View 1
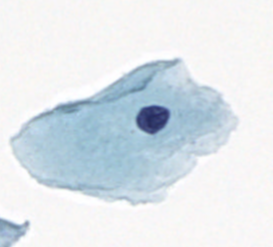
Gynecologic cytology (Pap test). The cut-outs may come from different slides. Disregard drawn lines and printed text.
Finding: intermediate squamous cell(s)
Category: normal cellular component
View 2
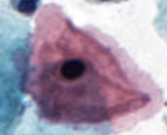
Finding: superficial squamous cell(s)
Category: normal cellular component
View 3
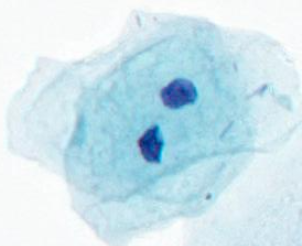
Finding: superficial squamous cell(s)
Category: normal cellular component
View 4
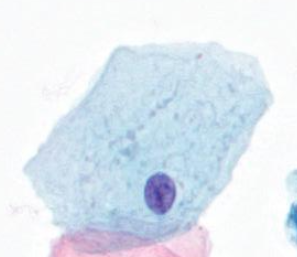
Finding: intermediate squamous cell(s)
Category: normal cellular component